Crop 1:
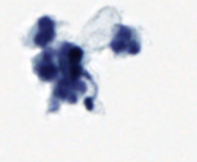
Cervical cytology, Papanicolaou stain.
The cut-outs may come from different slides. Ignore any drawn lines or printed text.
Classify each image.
Interpretation: polymorphonuclear neutrophil(s).
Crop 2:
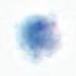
Trichomonas vaginalis.
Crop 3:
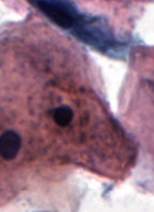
This shows superficial squamous cell(s).
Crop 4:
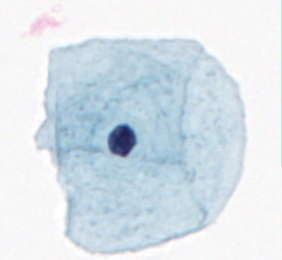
This shows intermediate squamous cell(s).